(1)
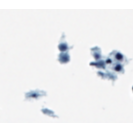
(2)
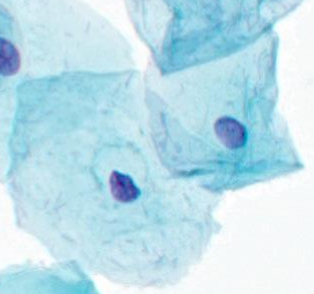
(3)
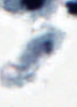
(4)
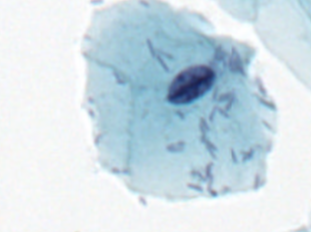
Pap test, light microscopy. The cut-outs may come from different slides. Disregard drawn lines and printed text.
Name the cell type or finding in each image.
Image 1: Trichomonas vaginalis
Image 2: intermediate squamous cell(s)
Image 3: Trichomonas vaginalis
Image 4: intermediate squamous cell(s)